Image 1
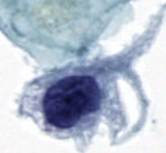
Papanicolaou-stained cervical cytology.
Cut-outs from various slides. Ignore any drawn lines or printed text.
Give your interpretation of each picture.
Seen here: high-grade squamous intraepithelial lesion (HSIL) (category: epithelial cell abnormality, squamous).
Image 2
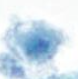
This shows Trichomonas vaginalis.
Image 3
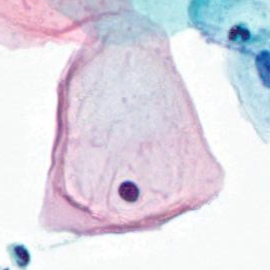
The finding here is superficial squamous cell(s).